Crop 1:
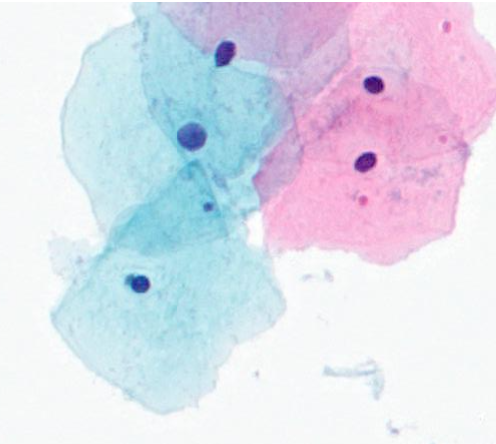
Cervical Pap test under the microscope.
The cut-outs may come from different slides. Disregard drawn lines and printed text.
Superficial squamous cell(s).
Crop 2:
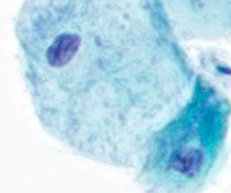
The finding here is shift in flora suggestive of bacterial vaginosis.
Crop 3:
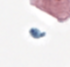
This shows Trichomonas vaginalis.
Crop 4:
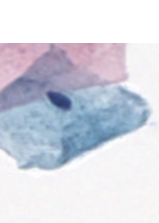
Intermediate squamous cell(s).
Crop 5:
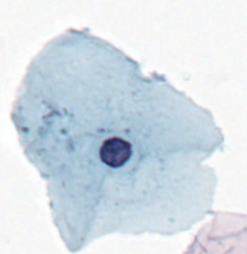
The finding here is intermediate squamous cell(s).
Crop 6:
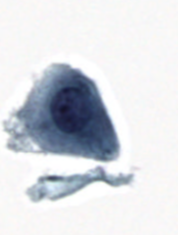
Interpretation: parabasal cell(s).
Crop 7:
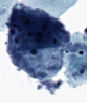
The finding here is shift in flora suggestive of bacterial vaginosis.
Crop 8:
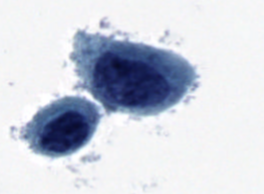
Seen here: ASC-H (category: epithelial cell abnormality, squamous).